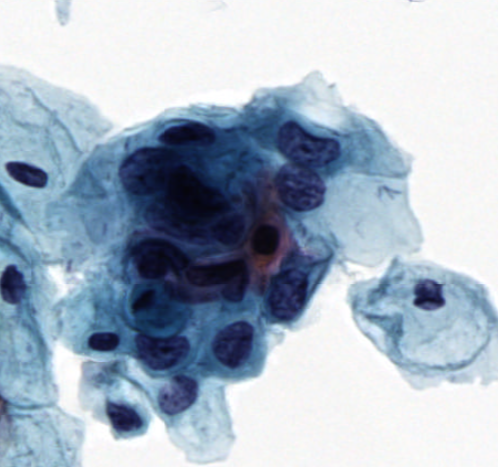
Cervical cytology, Papanicolaou stain.
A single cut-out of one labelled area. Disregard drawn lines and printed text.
{"finding": "LSIL", "category": "epithelial cell abnormality, squamous"}